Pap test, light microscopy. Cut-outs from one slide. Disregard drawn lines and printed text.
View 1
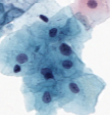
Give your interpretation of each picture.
Interpretation: intermediate squamous cell(s).
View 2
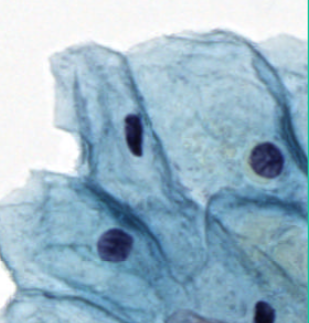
This shows intermediate squamous cell(s).
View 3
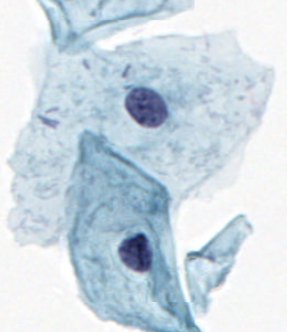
The finding here is intermediate squamous cell(s).
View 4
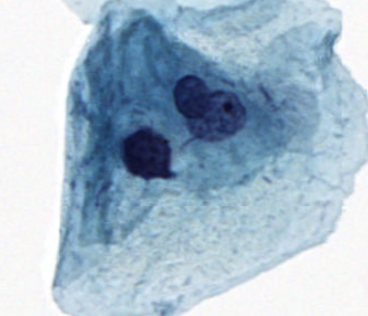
Atypical squamous cells of undetermined significance (ASC-US).
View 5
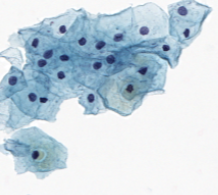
Interpretation: intermediate squamous cell(s).
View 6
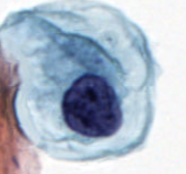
This shows LSIL.